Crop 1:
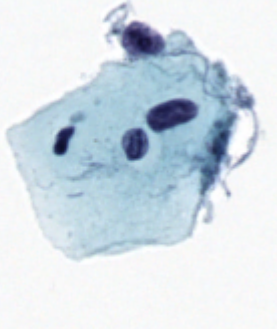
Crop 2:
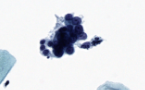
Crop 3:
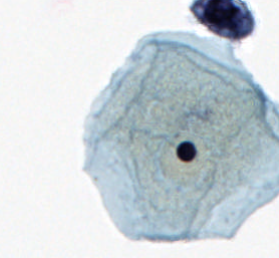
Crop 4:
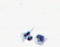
Papanicolaou-stained cervical cytology.
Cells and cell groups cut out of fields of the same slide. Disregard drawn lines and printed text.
Crop 1: intermediate squamous cell(s)
Crop 2: HSIL
Crop 3: superficial squamous cell(s)
Crop 4: neutrophil(s)